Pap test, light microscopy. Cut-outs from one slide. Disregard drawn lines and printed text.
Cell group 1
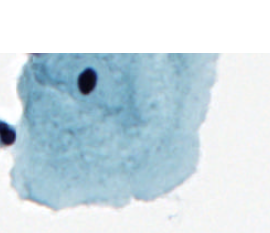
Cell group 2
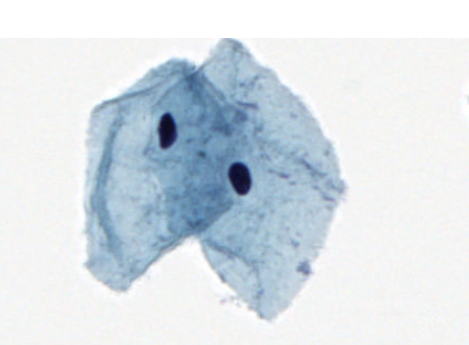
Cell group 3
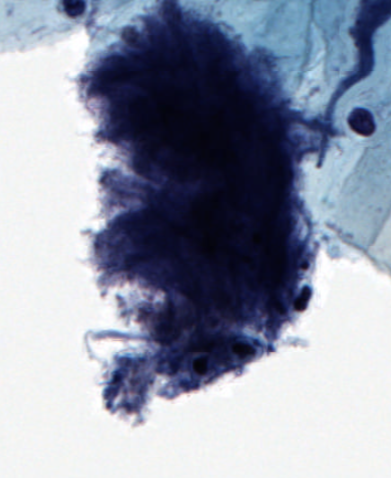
Cell group 1: superficial squamous cell(s)
Cell group 2: intermediate squamous cell(s)
Cell group 3: Actinomyces spp.